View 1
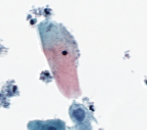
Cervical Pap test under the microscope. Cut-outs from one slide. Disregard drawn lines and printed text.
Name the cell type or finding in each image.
Superficial squamous cell(s).
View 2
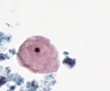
Interpretation: superficial squamous cell(s).
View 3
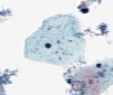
Superficial squamous cell(s). Category: normal cellular component.
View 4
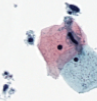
Interpretation: superficial squamous cell(s).
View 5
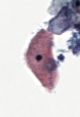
This shows superficial squamous cell(s).
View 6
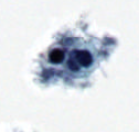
Interpretation: neutrophil(s).